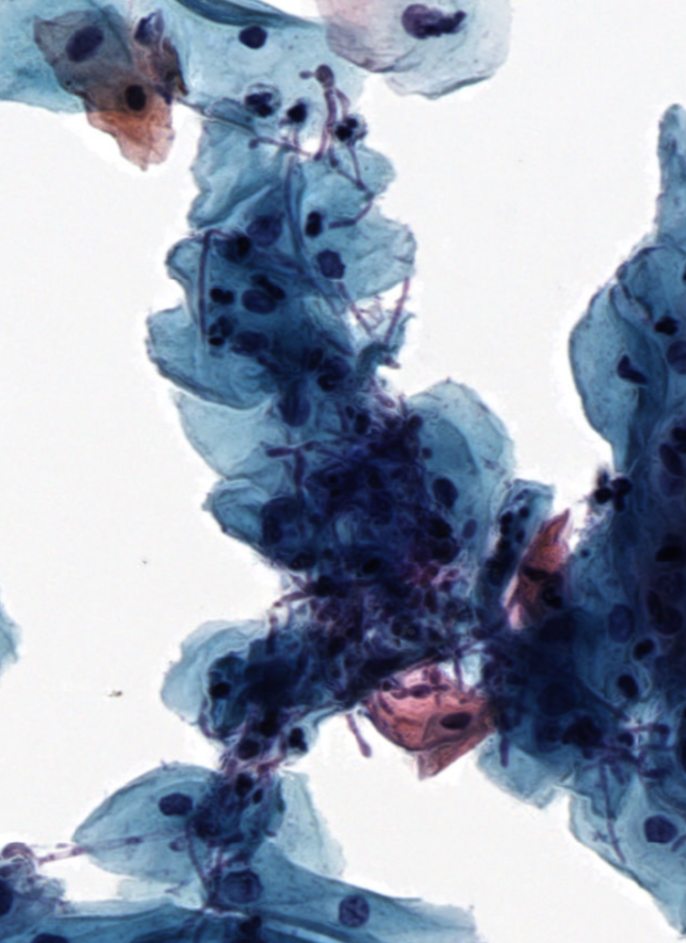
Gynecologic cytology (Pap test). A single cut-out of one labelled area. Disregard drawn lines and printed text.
Interpretation: fungal organisms morphologically consistent with Candida spp.